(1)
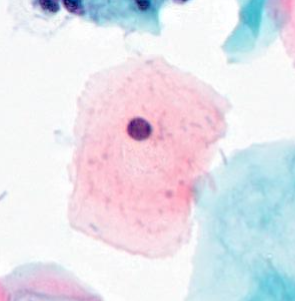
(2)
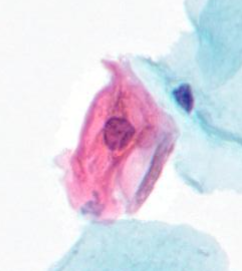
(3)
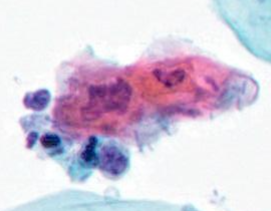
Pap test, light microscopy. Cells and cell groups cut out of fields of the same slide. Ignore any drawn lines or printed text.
Image 1: superficial squamous cell(s)
Image 2: atypical squamous cells of undetermined significance (ASC-US)
Image 3: cell(s) infected with herpes simplex virus (HSV)